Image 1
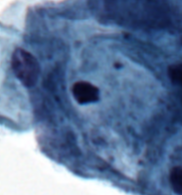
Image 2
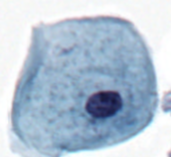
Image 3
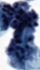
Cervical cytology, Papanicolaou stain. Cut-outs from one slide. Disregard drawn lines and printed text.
Image 1: superficial squamous cell(s)
Image 2: intermediate squamous cell(s)
Image 3: polymorphonuclear neutrophil(s)